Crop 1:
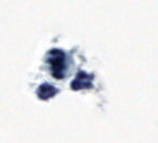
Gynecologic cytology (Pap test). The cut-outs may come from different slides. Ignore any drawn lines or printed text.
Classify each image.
This shows polymorphonuclear neutrophil(s).
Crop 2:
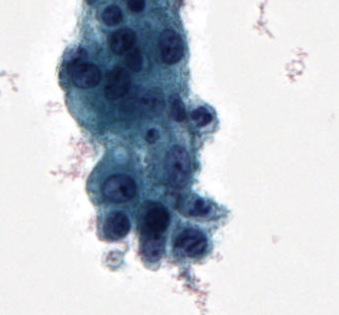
The finding here is LSIL.
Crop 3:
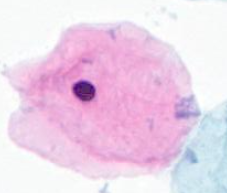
Read as superficial squamous cell(s).
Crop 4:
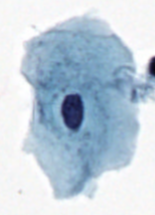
This shows intermediate squamous cell(s).